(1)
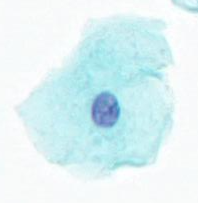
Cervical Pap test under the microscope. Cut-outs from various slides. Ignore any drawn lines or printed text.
Intermediate squamous cell(s). Category: normal cellular component.
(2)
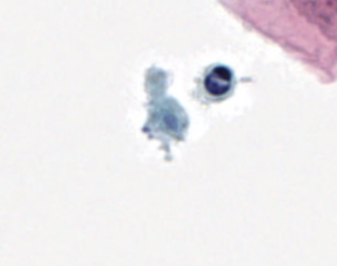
Trichomonas vaginalis.
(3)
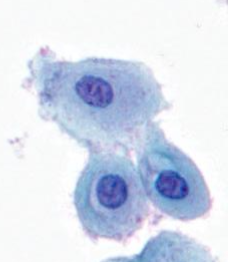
Squamous metaplasia.
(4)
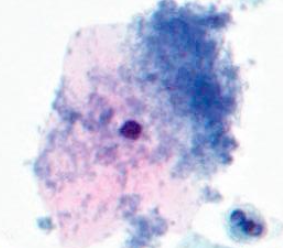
Seen here: shift in flora suggestive of bacterial vaginosis (category: organism).
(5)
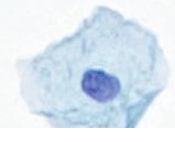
Read as atypical squamous cells of undetermined significance (ASC-US).
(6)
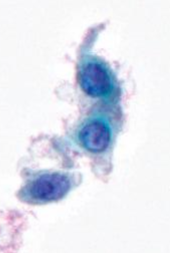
HSIL.